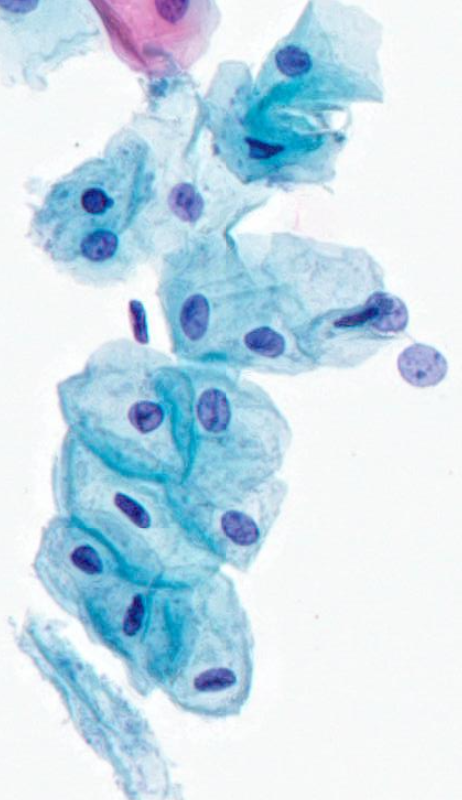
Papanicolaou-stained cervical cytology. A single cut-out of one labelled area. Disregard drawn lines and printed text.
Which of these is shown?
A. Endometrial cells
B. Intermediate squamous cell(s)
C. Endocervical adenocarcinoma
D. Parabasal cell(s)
B. Intermediate squamous cell(s)